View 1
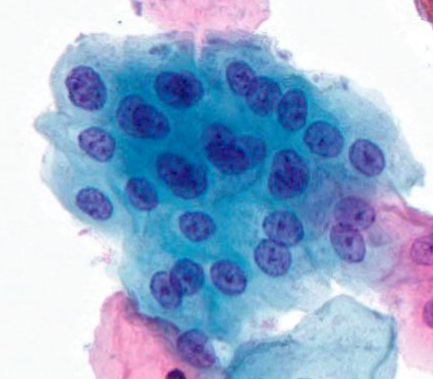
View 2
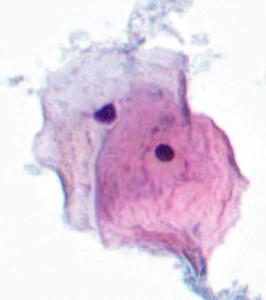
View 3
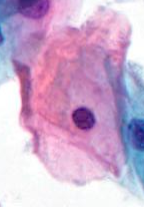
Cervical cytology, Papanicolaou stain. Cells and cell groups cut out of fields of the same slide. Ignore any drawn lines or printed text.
View 1: LSIL
View 2: superficial squamous cell(s)
View 3: superficial squamous cell(s)